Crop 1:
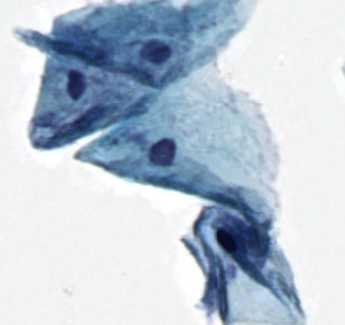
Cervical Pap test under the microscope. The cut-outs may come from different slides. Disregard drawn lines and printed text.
Finding: intermediate squamous cell(s)
Category: normal cellular component
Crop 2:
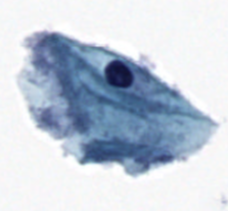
Finding: shift in flora suggestive of bacterial vaginosis
Category: organism
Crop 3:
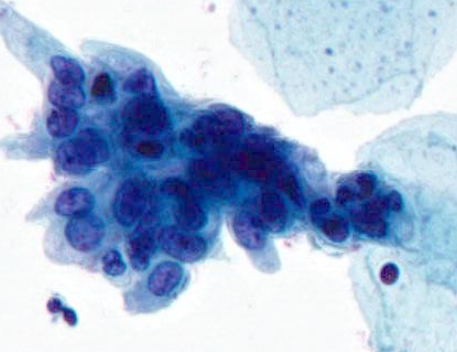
Finding: high-grade squamous intraepithelial lesion (HSIL)
Category: epithelial cell abnormality, squamous